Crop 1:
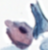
Papanicolaou-stained cervical cytology.
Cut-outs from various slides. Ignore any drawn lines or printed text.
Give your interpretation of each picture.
Read as superficial squamous cell(s).
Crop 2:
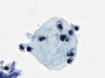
Intermediate squamous cell(s).